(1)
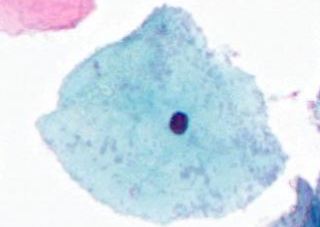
Cervical Pap test under the microscope.
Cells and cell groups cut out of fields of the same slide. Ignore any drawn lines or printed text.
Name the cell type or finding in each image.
Interpretation: superficial squamous cell(s).
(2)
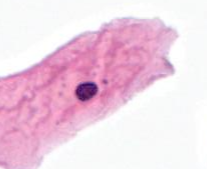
Superficial squamous cell(s).
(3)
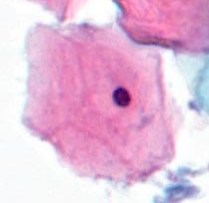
Superficial squamous cell(s). Category: normal cellular component.
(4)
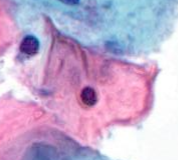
The finding here is superficial squamous cell(s).
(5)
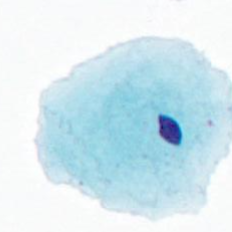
This shows superficial squamous cell(s).
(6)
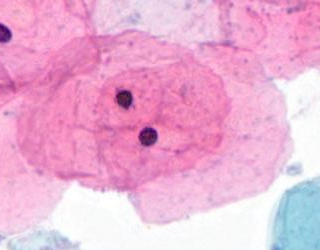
Interpretation: superficial squamous cell(s).